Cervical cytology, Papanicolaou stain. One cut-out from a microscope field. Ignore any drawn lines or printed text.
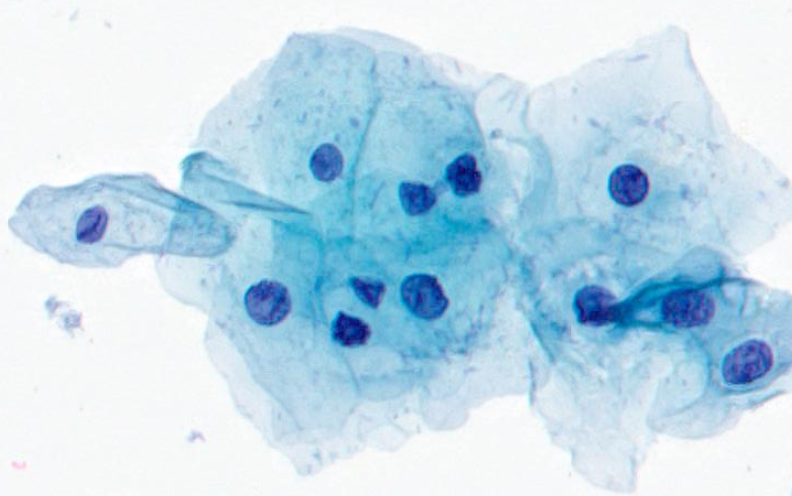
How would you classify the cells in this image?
Intermediate squamous cell(s). Category: normal cellular component.